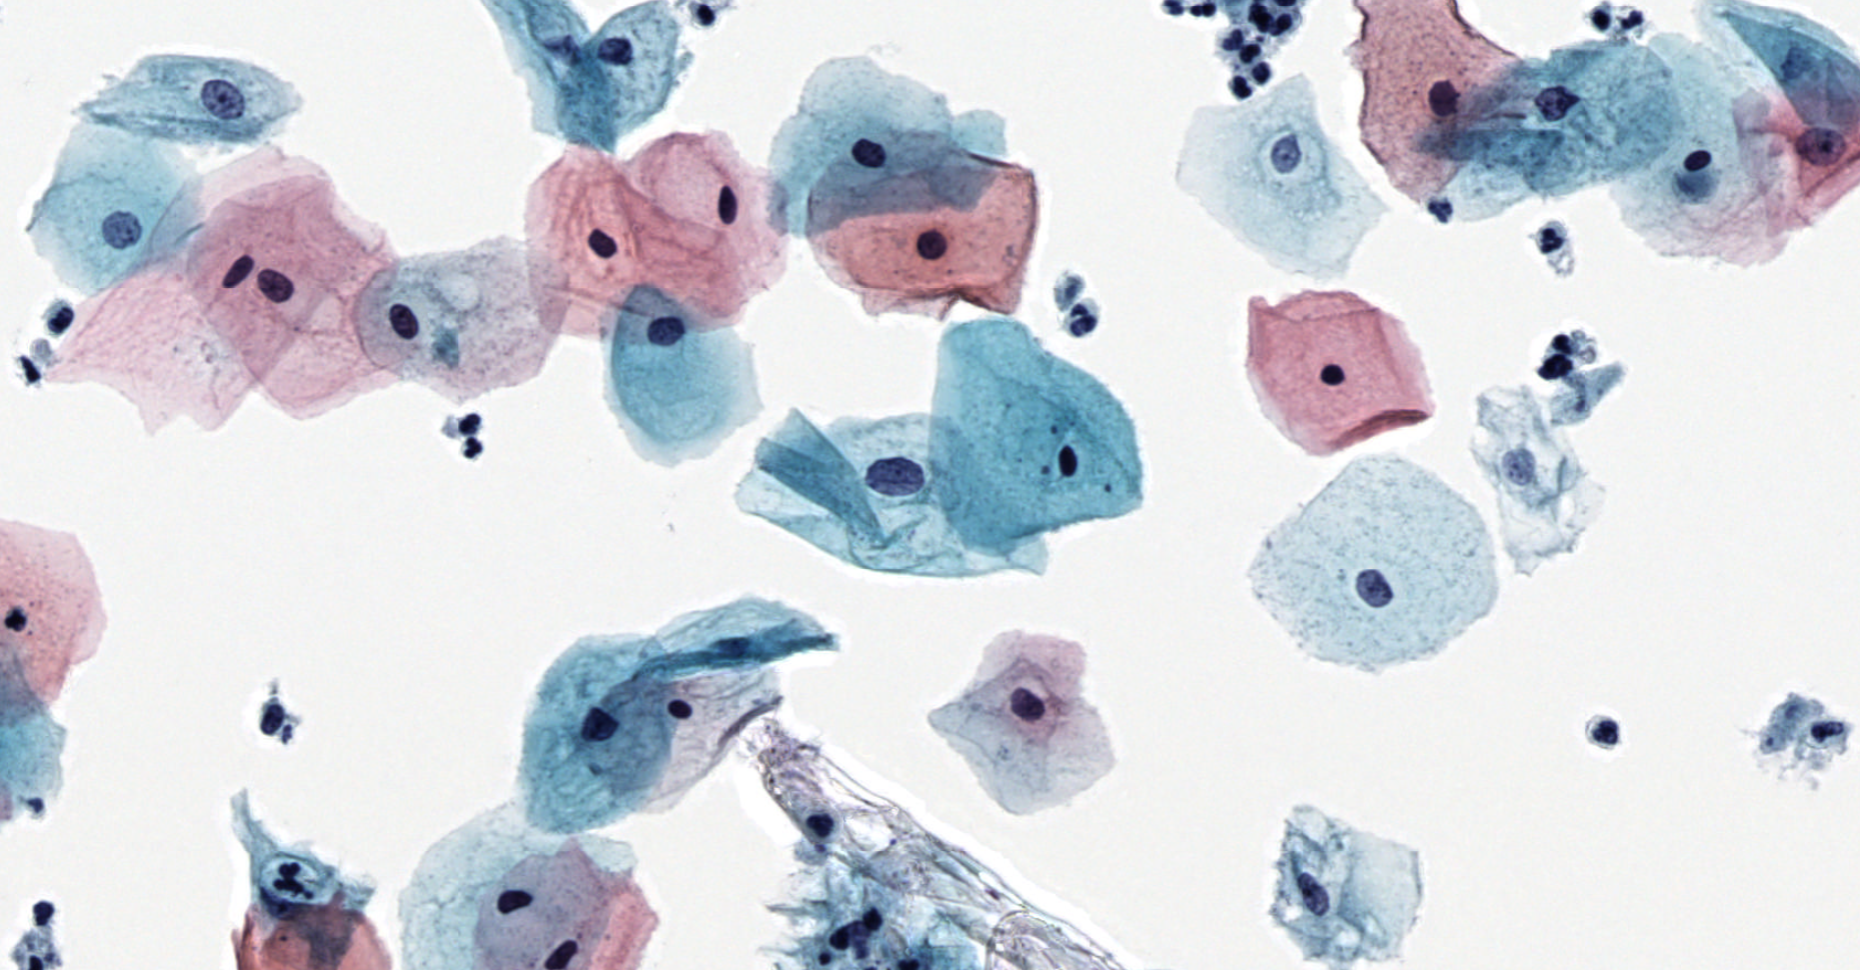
Gynecologic cytology (Pap test).
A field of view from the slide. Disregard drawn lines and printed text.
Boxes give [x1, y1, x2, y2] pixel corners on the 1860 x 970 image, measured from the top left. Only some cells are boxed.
Intermediate squamous cell(s) at [658, 285, 1267, 699]